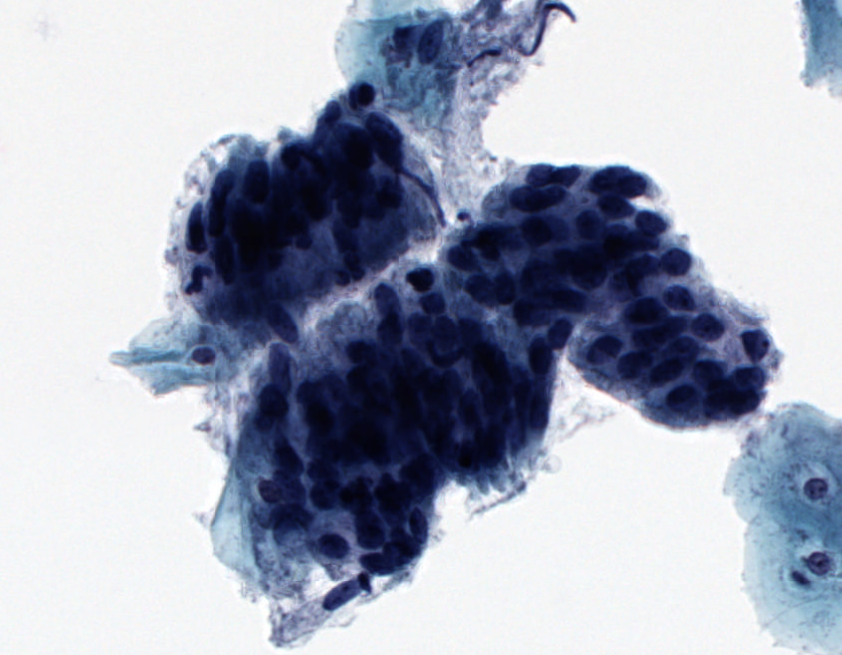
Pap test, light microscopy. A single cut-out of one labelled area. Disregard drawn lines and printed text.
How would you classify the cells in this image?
Read as endocervical glandular cell(s).